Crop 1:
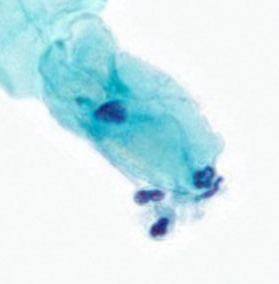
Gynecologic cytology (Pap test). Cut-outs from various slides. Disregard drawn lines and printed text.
Seen here: intermediate squamous cell(s) (category: normal cellular component).
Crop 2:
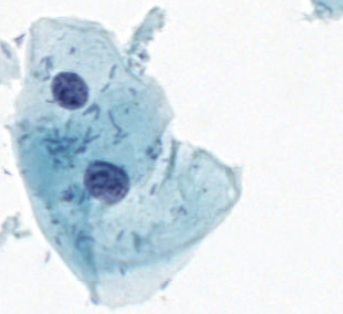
Read as intermediate squamous cell(s).
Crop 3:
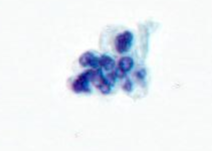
This shows neutrophil(s).
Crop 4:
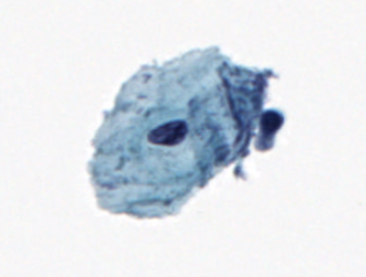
Intermediate squamous cell(s). Category: normal cellular component.